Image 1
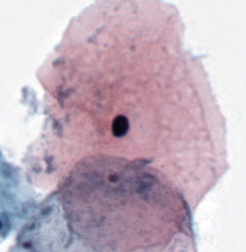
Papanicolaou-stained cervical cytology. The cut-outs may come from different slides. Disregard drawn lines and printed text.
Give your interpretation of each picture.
The finding here is superficial squamous cell(s).
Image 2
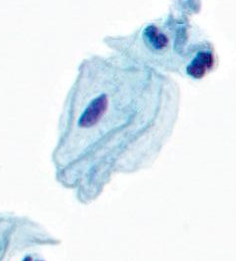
Interpretation: superficial squamous cell(s).
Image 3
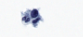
This shows polymorphonuclear neutrophil(s).
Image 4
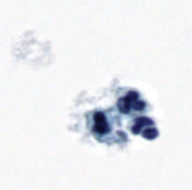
The finding here is polymorphonuclear neutrophil(s).